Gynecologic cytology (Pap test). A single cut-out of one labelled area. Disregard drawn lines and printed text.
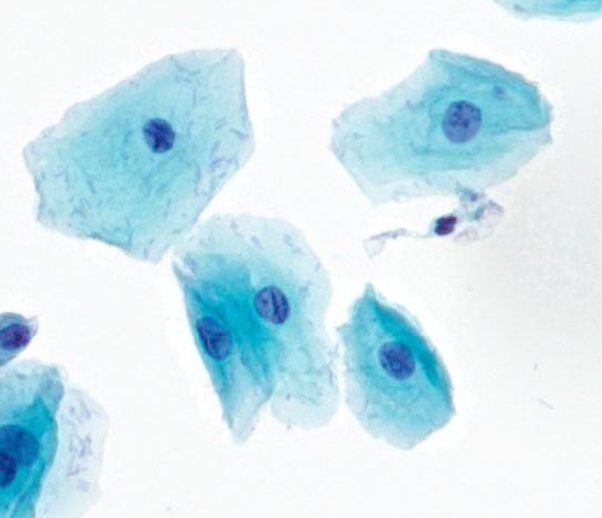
The finding here is intermediate squamous cell(s).